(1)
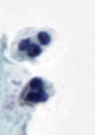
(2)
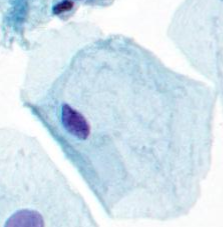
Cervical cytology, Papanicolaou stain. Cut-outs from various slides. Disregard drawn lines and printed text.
{"image_1": "neutrophil(s)", "image_2": "superficial squamous cell(s)"}